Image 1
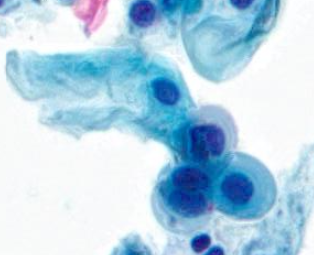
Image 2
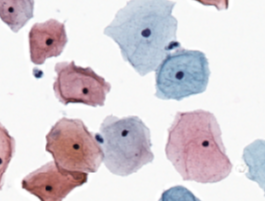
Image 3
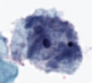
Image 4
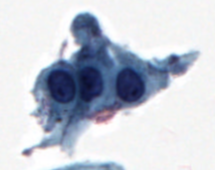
Gynecologic cytology (Pap test).
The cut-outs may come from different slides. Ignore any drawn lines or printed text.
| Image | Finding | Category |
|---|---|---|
| 1 | parabasal cell(s) | normal cellular component |
| 2 | superficial squamous cell(s) | normal cellular component |
| 3 | Gardnerella vaginalis | organism |
| 4 | squamous metaplasia | non-neoplastic finding |